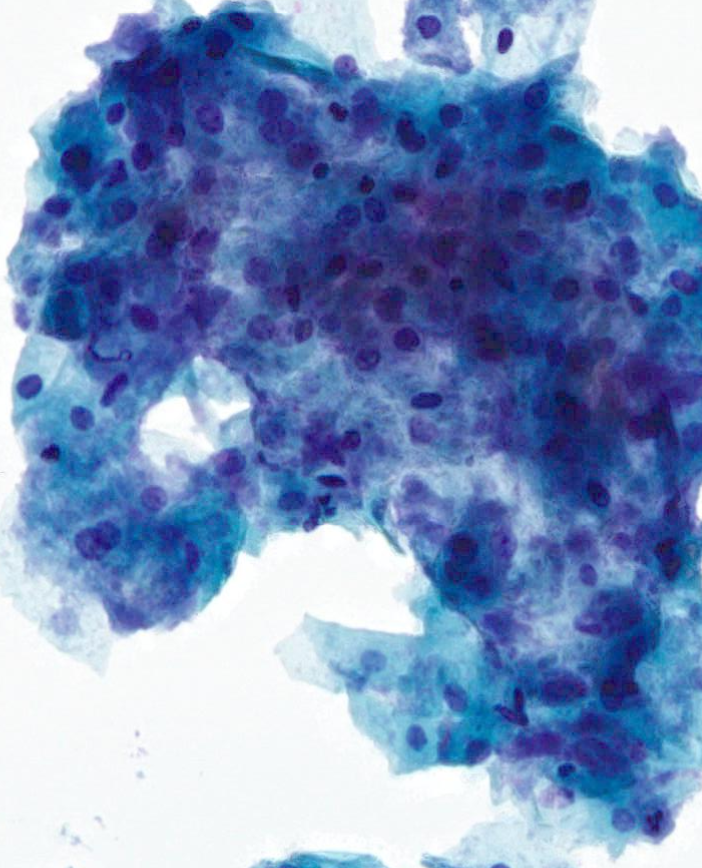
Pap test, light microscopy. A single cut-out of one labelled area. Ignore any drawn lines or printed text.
Seen here: Gardnerella vaginalis (shift in flora suggestive of bacterial vaginosis) (category: organism).